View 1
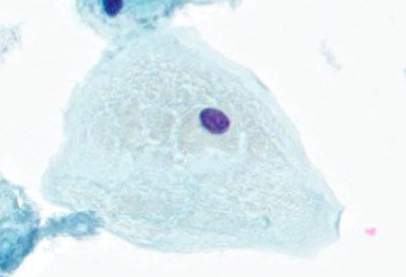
Papanicolaou-stained cervical cytology.
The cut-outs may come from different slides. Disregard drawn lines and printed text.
{"finding": "superficial squamous cell(s)", "category": "normal cellular component"}
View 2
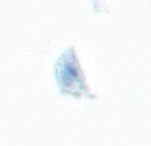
{"finding": "Trichomonas vaginalis", "category": "organism"}
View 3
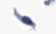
{"finding": "endocervical cell(s)", "category": "normal cellular component"}
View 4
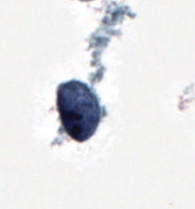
{"finding": "HSIL", "category": "epithelial cell abnormality, squamous"}
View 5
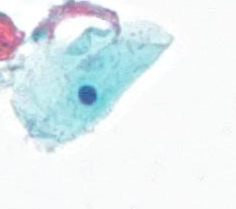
{"finding": "intermediate squamous cell(s)", "category": "normal cellular component"}